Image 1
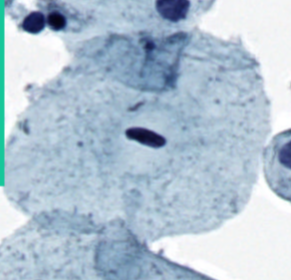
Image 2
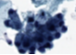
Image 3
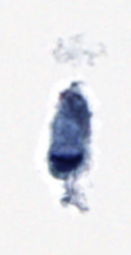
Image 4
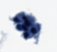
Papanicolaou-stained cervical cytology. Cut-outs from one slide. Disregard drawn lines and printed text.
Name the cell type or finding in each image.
Image 1: superficial squamous cell(s)
Image 2: endocervical glandular cell(s)
Image 3: endocervical glandular cell(s)
Image 4: endocervical glandular cell(s)